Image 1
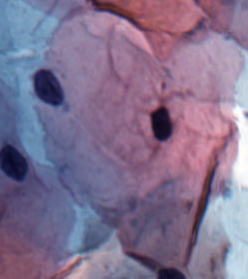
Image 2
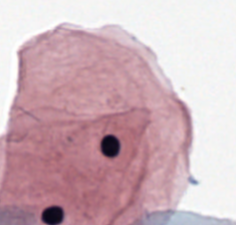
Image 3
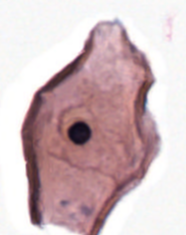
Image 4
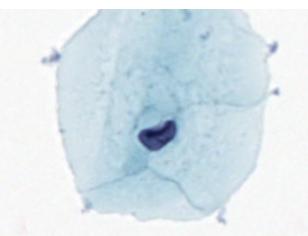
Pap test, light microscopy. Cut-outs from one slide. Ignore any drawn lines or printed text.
{"image_1": "superficial squamous cell(s)", "image_2": "superficial squamous cell(s)", "image_3": "superficial squamous cell(s)", "image_4": "superficial squamous cell(s)"}